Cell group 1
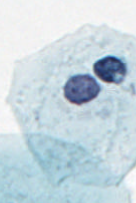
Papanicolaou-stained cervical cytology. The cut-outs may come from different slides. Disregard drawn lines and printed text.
Finding: intermediate squamous cell(s)
Category: normal cellular component
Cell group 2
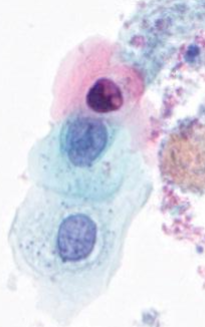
Finding: ASC-US
Category: epithelial cell abnormality, squamous
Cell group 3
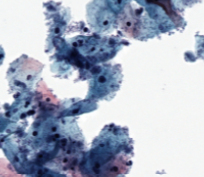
Finding: shift in flora suggestive of bacterial vaginosis
Category: organism
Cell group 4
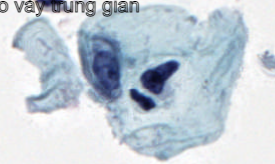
Finding: intermediate squamous cell(s)
Category: normal cellular component